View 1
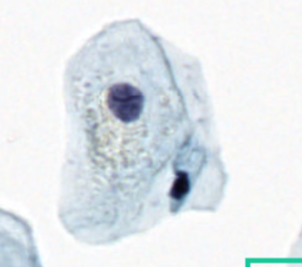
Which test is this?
Cervical cytology, Papanicolaou stain.
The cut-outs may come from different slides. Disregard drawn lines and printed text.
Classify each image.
Intermediate squamous cell(s).
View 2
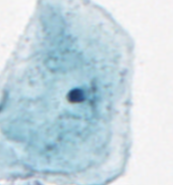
Superficial squamous cell(s).
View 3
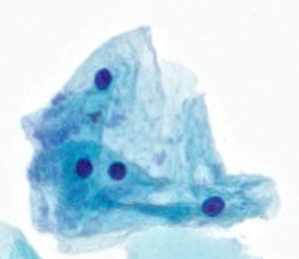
The finding here is Gardnerella vaginalis (shift in flora suggestive of bacterial vaginosis).
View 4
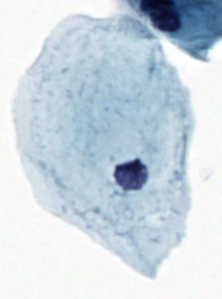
Interpretation: intermediate squamous cell(s).
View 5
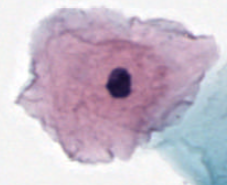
Read as superficial squamous cell(s).
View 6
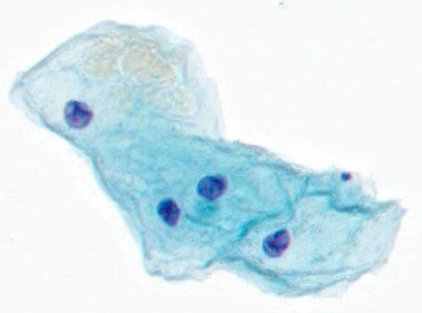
Interpretation: intermediate squamous cell(s).